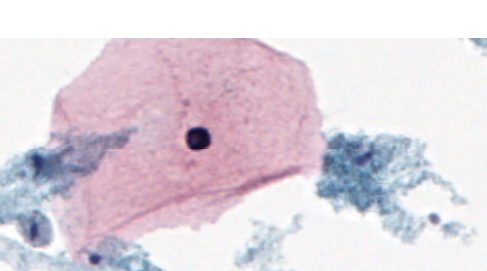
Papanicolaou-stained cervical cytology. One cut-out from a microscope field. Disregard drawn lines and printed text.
Interpretation: superficial squamous cell(s).